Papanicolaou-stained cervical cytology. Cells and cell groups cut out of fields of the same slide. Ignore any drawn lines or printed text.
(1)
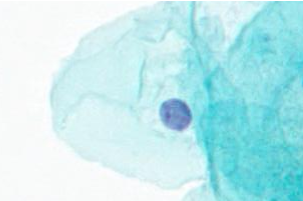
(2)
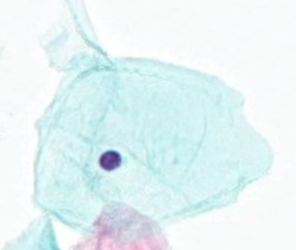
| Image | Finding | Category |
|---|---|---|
| 1 | intermediate squamous cell(s) | normal cellular component |
| 2 | superficial squamous cell(s) | normal cellular component |